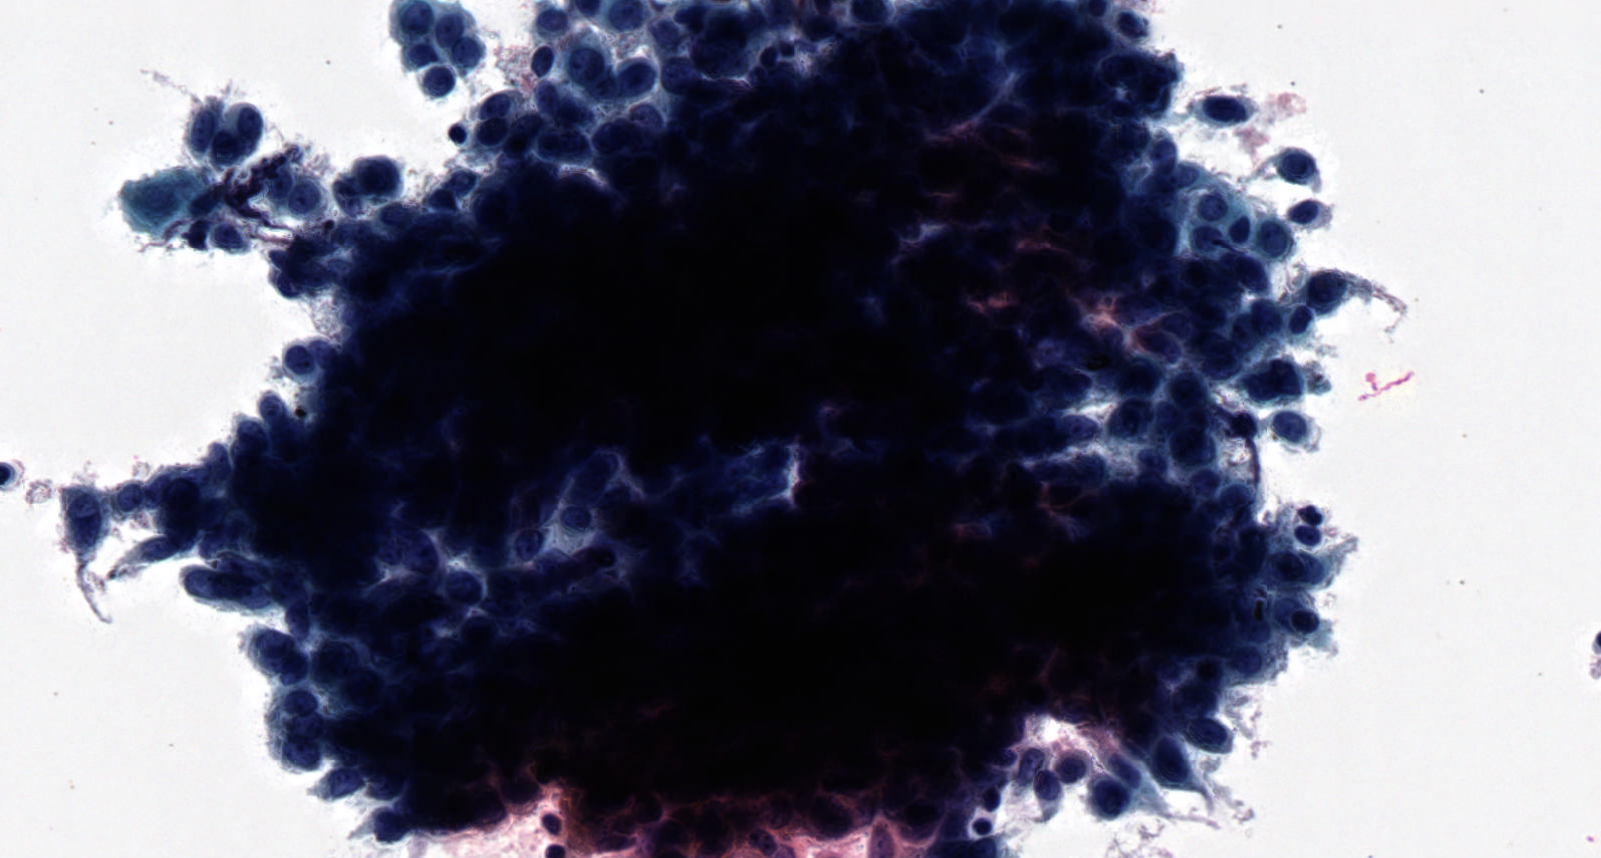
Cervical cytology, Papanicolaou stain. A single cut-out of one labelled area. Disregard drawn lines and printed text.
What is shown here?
Read as ASC-H.